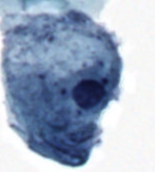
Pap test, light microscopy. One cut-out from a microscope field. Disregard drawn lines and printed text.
This shows intermediate squamous cell(s).